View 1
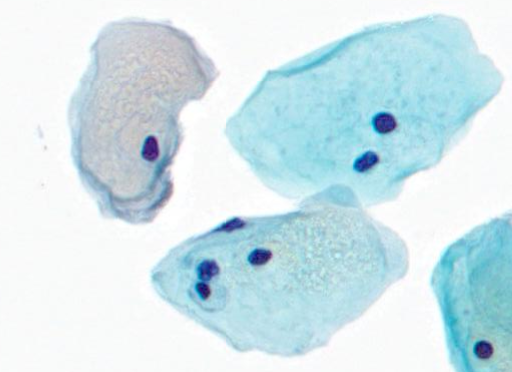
Papanicolaou-stained cervical cytology.
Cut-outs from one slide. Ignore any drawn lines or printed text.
The finding here is superficial squamous cell(s).
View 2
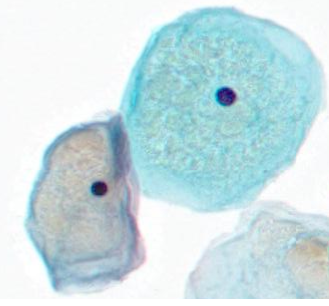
Read as superficial squamous cell(s).